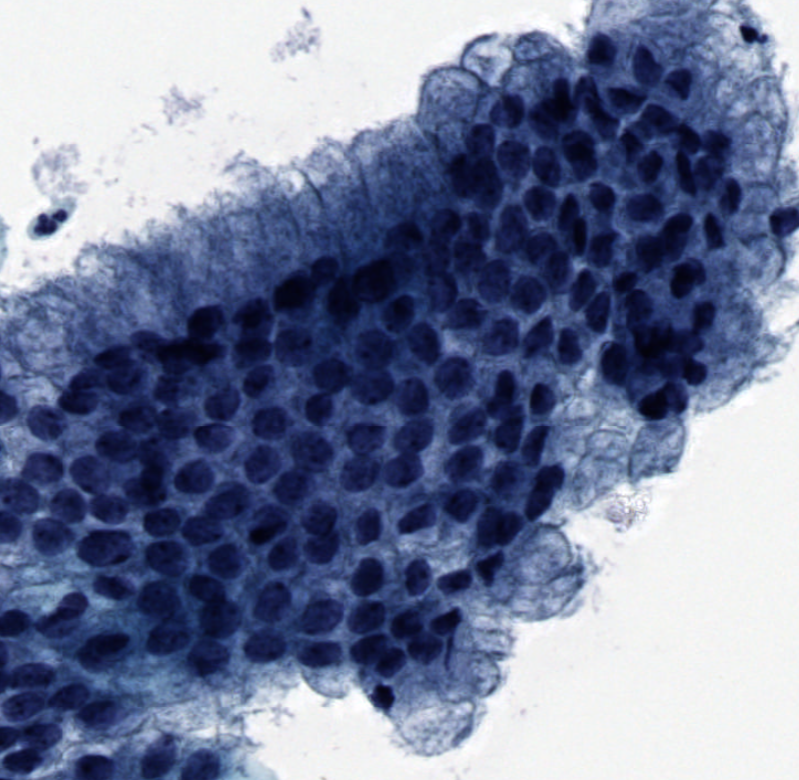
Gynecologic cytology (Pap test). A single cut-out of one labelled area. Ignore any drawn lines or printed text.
Endocervical cell(s). Category: normal cellular component.